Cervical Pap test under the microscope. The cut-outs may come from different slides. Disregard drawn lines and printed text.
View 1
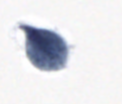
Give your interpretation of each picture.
This shows Trichomonas vaginalis.
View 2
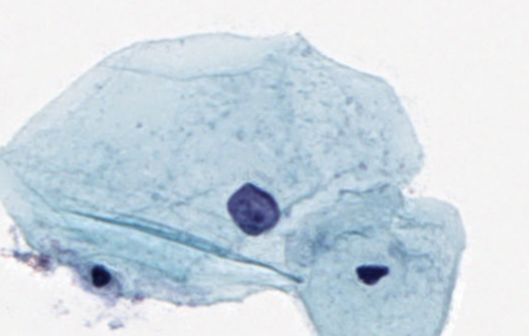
This shows intermediate squamous cell(s).
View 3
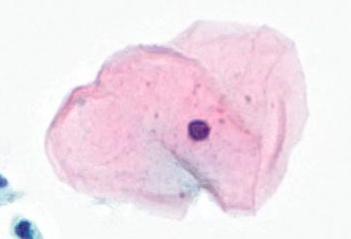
Interpretation: superficial squamous cell(s).
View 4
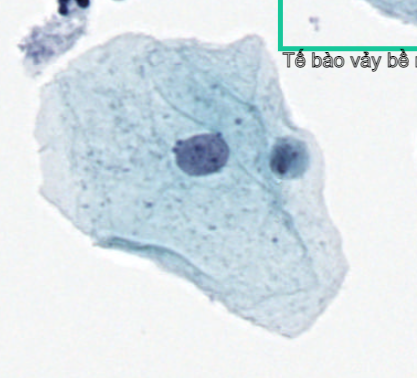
Intermediate squamous cell(s).
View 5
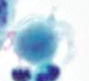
This shows Trichomonas vaginalis.